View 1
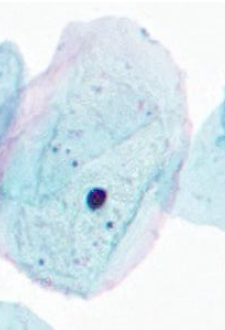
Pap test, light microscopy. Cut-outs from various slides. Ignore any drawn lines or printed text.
This shows superficial squamous cell(s).
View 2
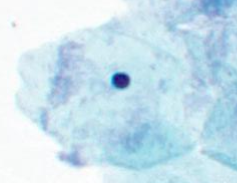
Intermediate squamous cell(s).
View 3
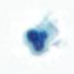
This shows neutrophil(s).
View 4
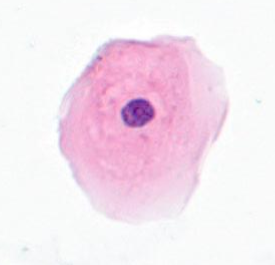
This shows keratotic change.
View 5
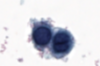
Interpretation: HSV-infected cell(s).